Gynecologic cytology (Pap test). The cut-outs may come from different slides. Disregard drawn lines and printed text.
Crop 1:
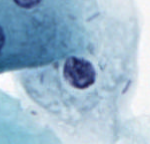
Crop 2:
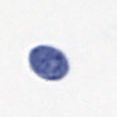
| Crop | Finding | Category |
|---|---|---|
| 1 | intermediate squamous cell(s) | normal cellular component |
| 2 | lymphocyte(s) | - |